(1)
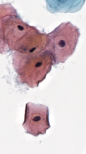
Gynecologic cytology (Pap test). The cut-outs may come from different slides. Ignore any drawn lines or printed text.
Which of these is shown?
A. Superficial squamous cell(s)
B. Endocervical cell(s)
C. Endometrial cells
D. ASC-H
A. Superficial squamous cell(s)
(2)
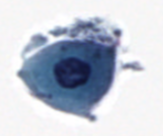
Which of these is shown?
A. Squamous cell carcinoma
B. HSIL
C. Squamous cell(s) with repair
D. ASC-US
D. ASC-US